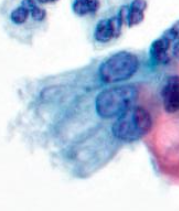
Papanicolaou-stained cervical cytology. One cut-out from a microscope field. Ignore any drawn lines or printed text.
Endocervical cell(s). Category: normal cellular component.